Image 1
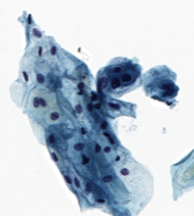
Pap test, light microscopy.
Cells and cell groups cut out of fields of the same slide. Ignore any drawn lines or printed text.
Interpretation: intermediate squamous cell(s).
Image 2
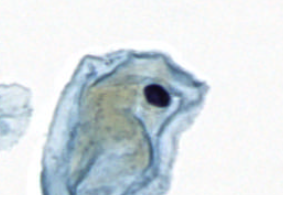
Read as superficial squamous cell(s).
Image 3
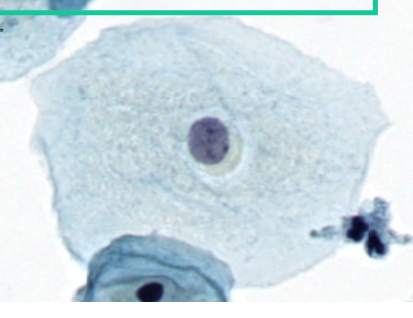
The finding here is intermediate squamous cell(s).